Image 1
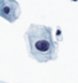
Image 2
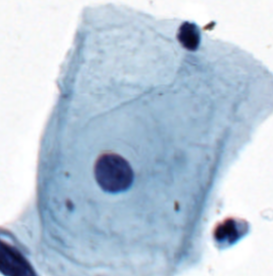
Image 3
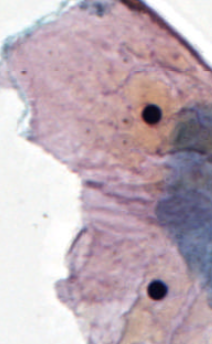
Cervical cytology, Papanicolaou stain.
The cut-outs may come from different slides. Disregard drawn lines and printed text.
{"image_1": "LSIL", "image_2": "intermediate squamous cell(s)", "image_3": "superficial squamous cell(s)"}